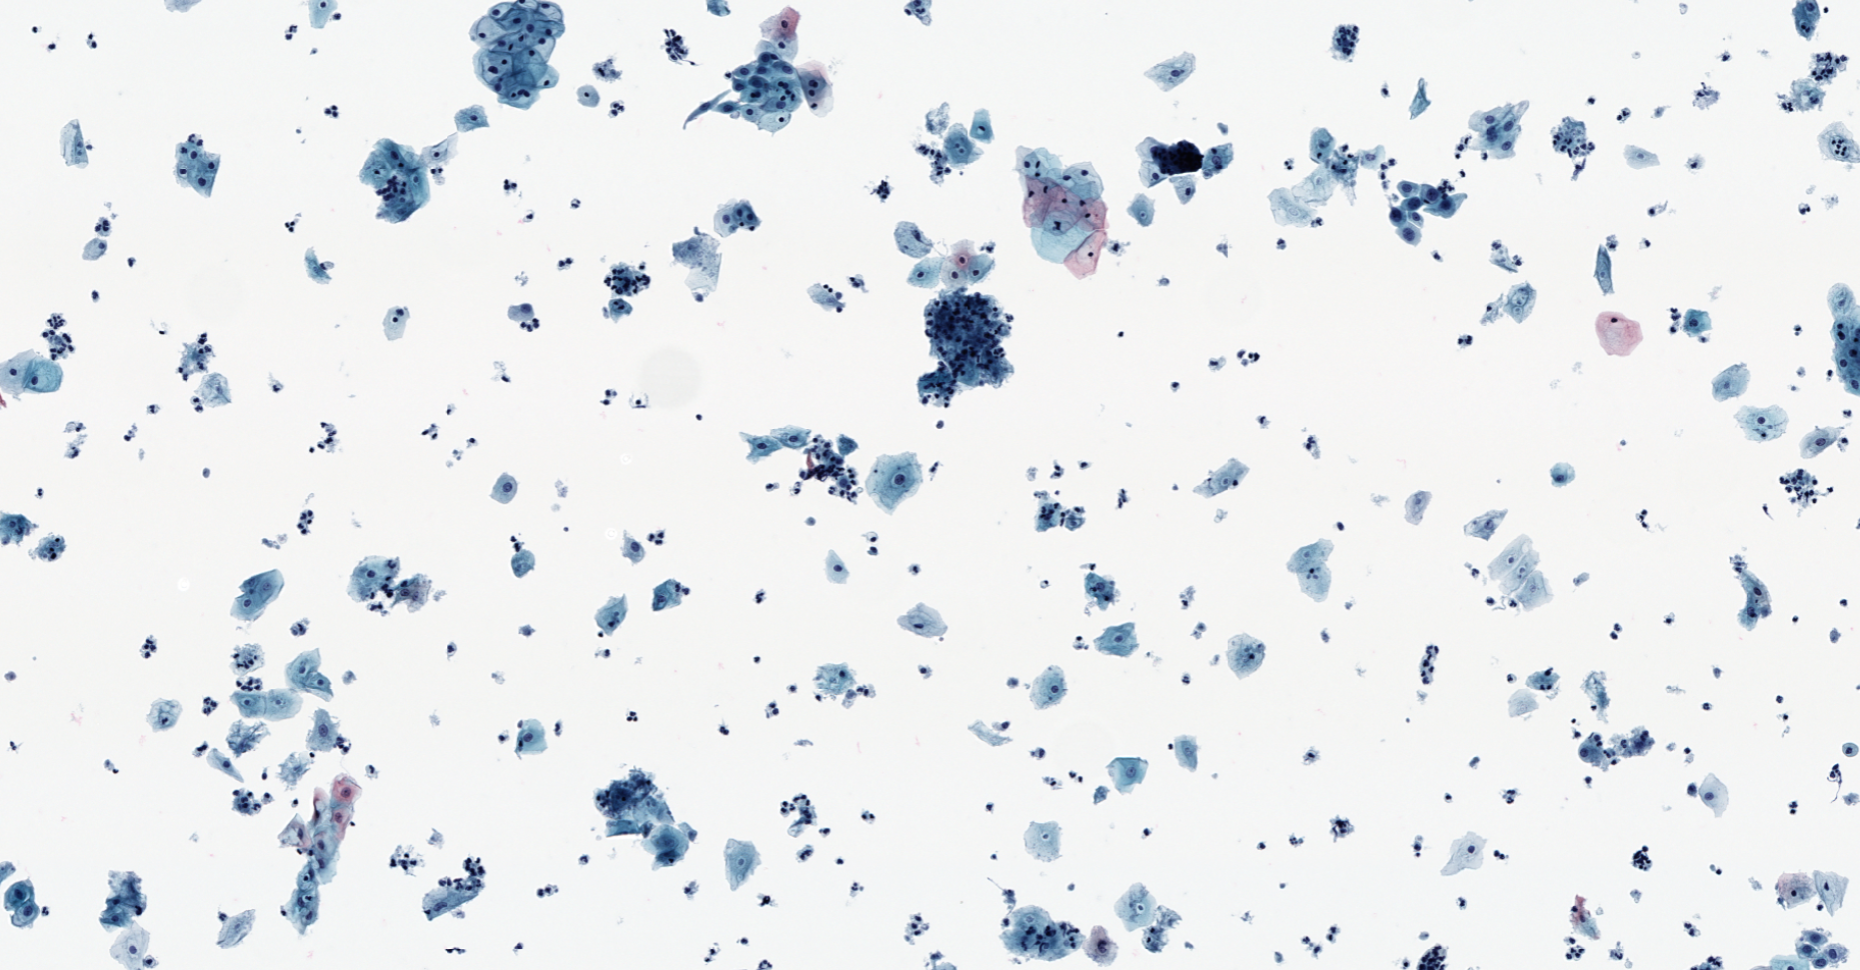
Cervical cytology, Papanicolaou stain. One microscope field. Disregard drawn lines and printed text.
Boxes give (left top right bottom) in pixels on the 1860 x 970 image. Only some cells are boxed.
Intermediate squamous cell(s) at (850 425 955 536)